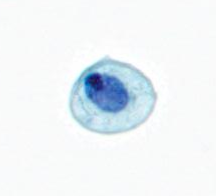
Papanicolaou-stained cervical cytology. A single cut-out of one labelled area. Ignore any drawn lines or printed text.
Seen here: ASC-US (category: epithelial cell abnormality, squamous).